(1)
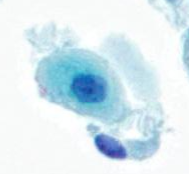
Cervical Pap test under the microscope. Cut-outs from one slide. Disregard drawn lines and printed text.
Read as squamous metaplasia.
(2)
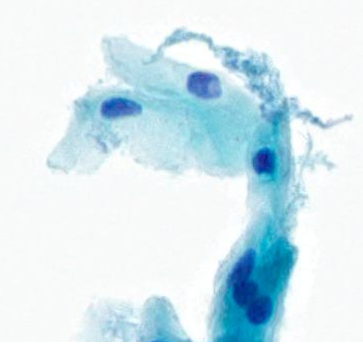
Squamous metaplasia. Category: non-neoplastic finding.
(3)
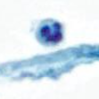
Interpretation: neutrophil(s).
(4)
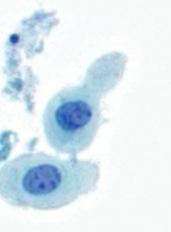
Interpretation: squamous metaplasia.
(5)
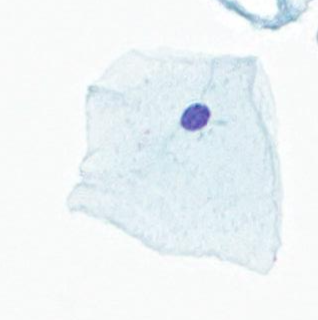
The finding here is superficial squamous cell(s).